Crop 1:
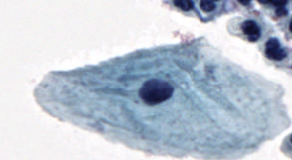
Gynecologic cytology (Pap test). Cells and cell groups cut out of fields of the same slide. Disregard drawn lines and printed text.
Squamous cell(s) with repair. Category: non-neoplastic finding.
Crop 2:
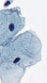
The finding here is intermediate squamous cell(s).
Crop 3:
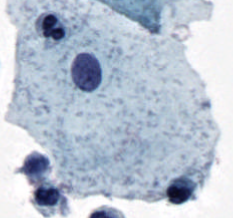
Read as intermediate squamous cell(s).
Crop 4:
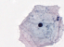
Superficial squamous cell(s). Category: normal cellular component.
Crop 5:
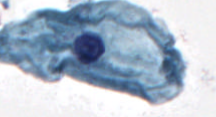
Squamous cell(s) with repair.